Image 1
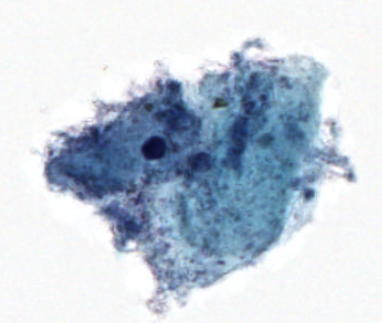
Cervical Pap test under the microscope.
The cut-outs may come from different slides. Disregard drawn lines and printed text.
Seen here: Gardnerella vaginalis (shift in flora suggestive of bacterial vaginosis) (category: organism).
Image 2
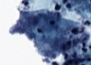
Gardnerella vaginalis (shift in flora suggestive of bacterial vaginosis).